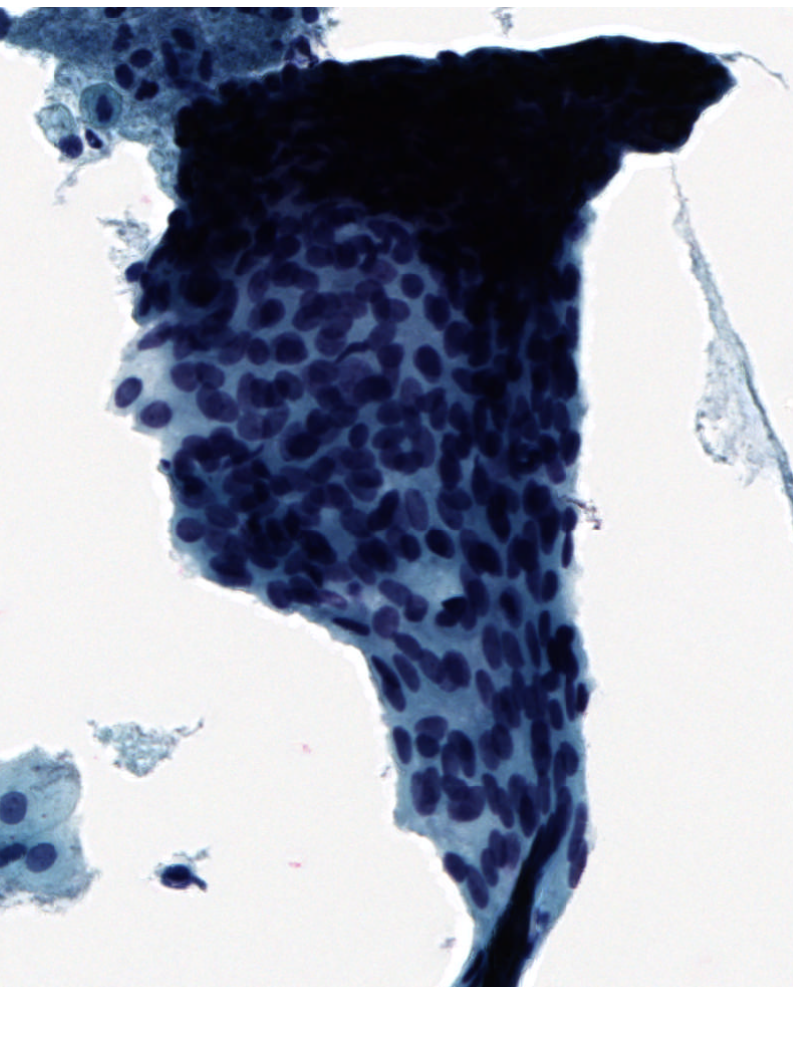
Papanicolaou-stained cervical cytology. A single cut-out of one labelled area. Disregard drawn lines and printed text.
The finding here is parabasal cell(s).